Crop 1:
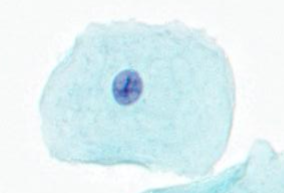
Cervical Pap test under the microscope.
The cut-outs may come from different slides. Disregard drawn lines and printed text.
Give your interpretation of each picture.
Intermediate squamous cell(s). Category: normal cellular component.
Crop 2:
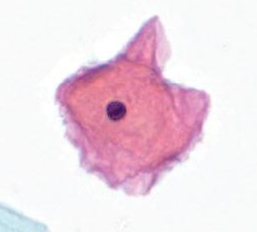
Read as superficial squamous cell(s).